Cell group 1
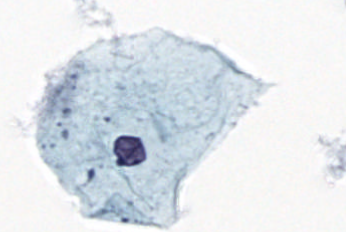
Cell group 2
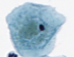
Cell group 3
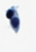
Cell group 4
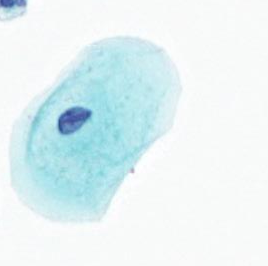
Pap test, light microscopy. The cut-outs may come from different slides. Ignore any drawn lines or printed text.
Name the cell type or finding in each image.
Cell group 1: superficial squamous cell(s)
Cell group 2: pregnancy-associated change
Cell group 3: squamous metaplasia
Cell group 4: intermediate squamous cell(s)